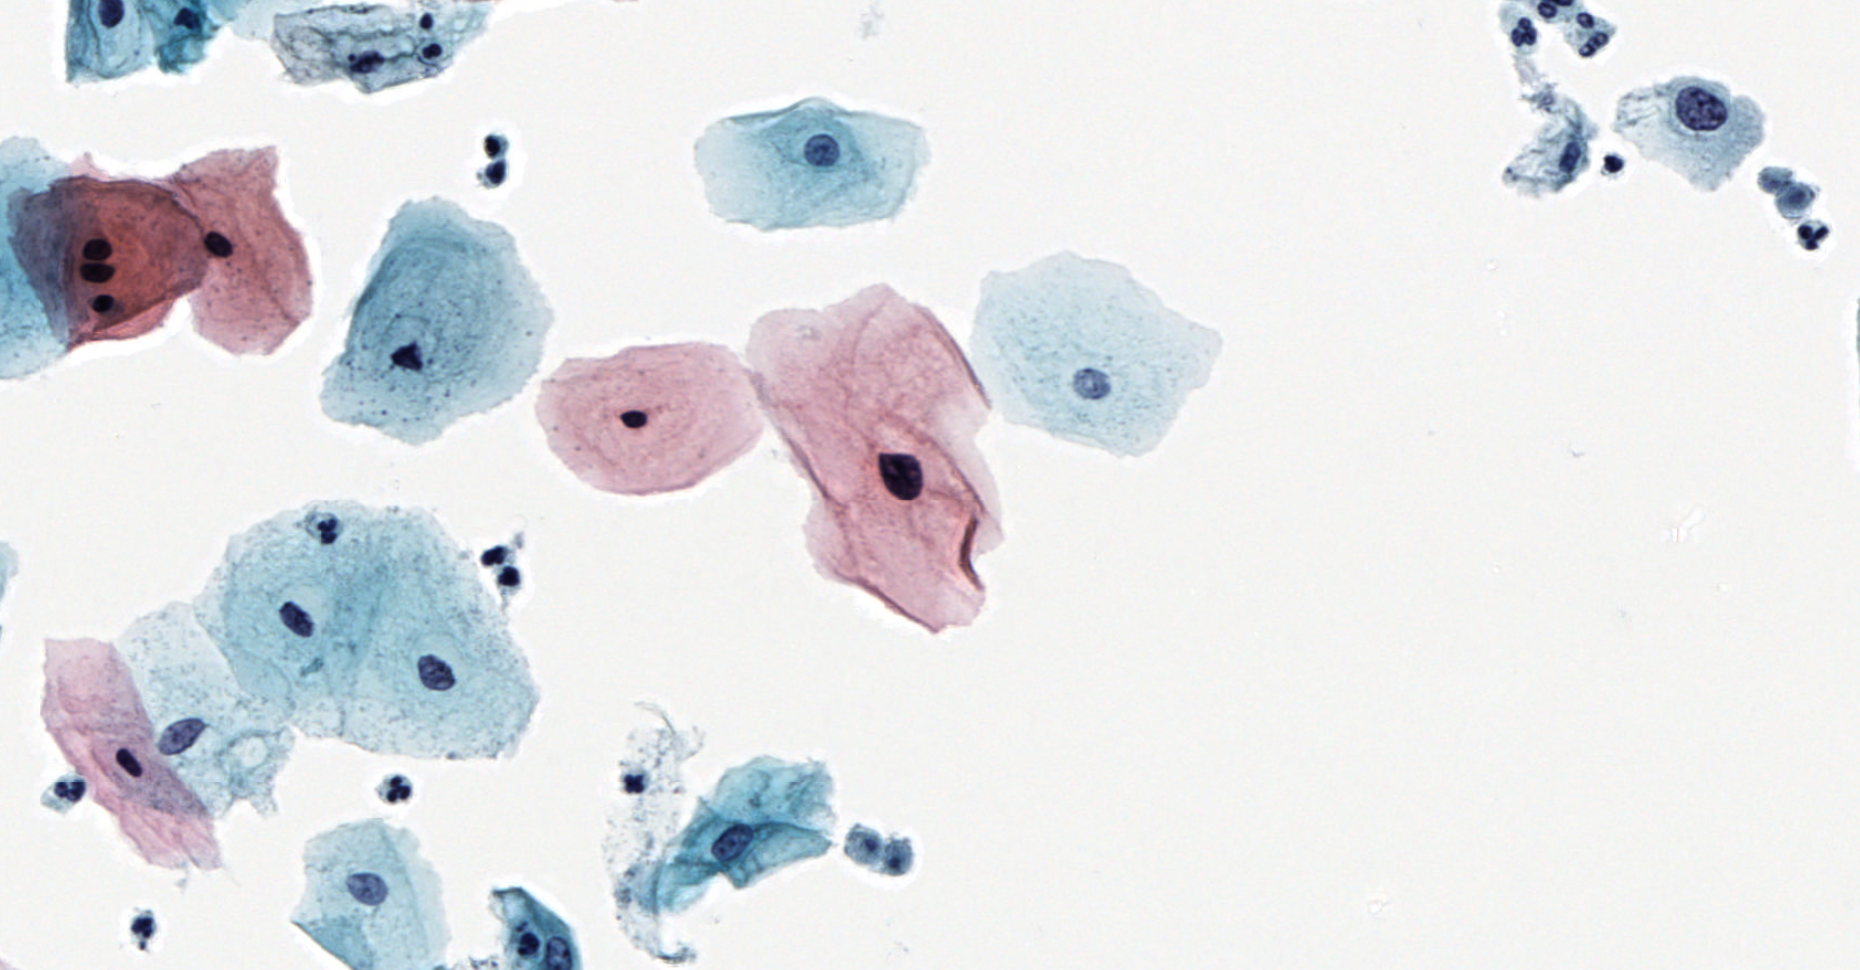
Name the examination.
Papanicolaou-stained cervical cytology.
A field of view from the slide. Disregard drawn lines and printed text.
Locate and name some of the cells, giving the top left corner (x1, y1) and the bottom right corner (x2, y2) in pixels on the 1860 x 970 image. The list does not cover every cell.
1. Superficial squamous cell(s): x1=656, y1=226, x2=1176, y2=654